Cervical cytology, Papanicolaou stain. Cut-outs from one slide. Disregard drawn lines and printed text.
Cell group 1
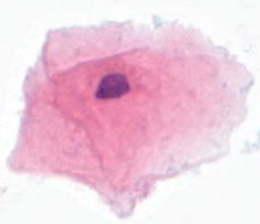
Superficial squamous cell(s). Category: normal cellular component.
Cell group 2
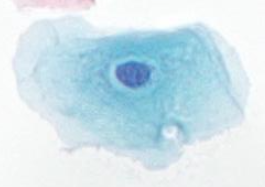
Intermediate squamous cell(s).
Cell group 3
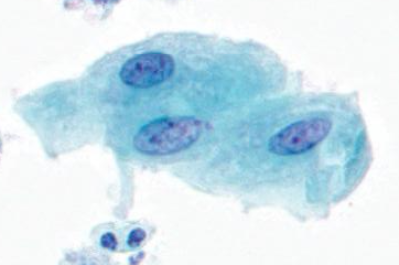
Squamous metaplasia. Category: non-neoplastic finding.
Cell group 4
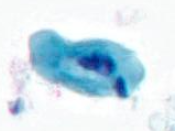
Seen here: squamous metaplasia (category: non-neoplastic finding).
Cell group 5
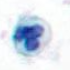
The finding here is neutrophil(s).
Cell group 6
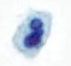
Interpretation: neutrophil(s).